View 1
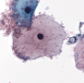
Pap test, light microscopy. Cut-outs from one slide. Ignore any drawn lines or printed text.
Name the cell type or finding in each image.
This shows superficial squamous cell(s).
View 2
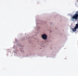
Superficial squamous cell(s).
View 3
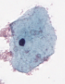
The finding here is intermediate squamous cell(s).
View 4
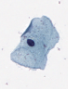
Interpretation: intermediate squamous cell(s).
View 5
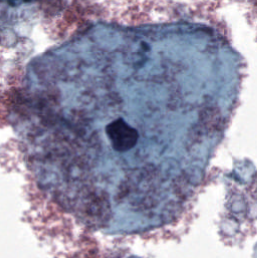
Intermediate squamous cell(s).
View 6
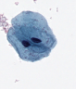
Seen here: intermediate squamous cell(s) (category: normal cellular component).